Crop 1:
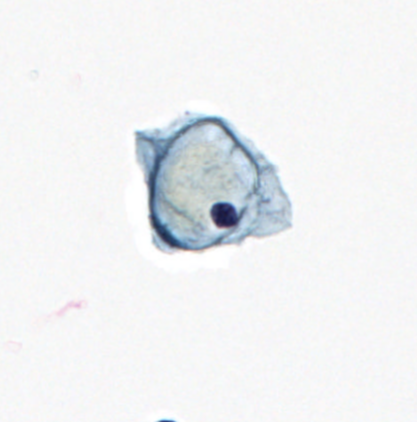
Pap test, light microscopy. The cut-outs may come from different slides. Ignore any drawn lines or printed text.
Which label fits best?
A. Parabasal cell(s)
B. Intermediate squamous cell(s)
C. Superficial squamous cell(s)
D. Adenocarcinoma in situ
B. Intermediate squamous cell(s)
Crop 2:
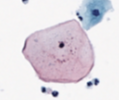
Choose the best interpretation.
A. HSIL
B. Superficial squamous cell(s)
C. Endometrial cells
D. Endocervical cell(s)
B. Superficial squamous cell(s)